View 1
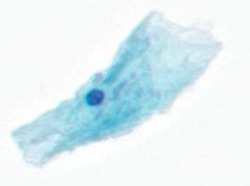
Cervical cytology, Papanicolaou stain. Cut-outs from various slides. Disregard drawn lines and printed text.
{"finding": "intermediate squamous cell(s)", "category": "normal cellular component"}
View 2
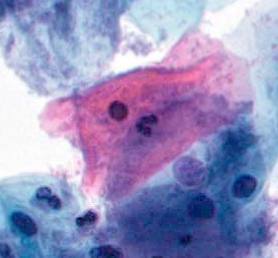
{"finding": "superficial squamous cell(s)", "category": "normal cellular component"}
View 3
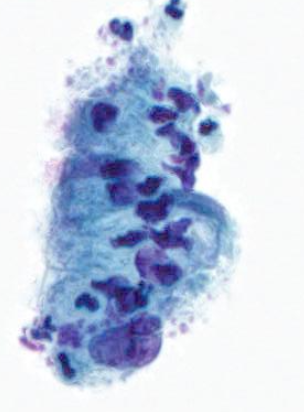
{"finding": "endocervical cell(s)", "category": "normal cellular component"}
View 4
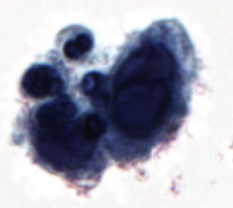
{"finding": "HSV-infected cell(s)", "category": "organism"}